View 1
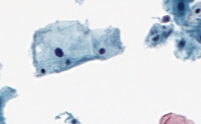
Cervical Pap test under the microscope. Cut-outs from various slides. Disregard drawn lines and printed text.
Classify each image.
Gardnerella vaginalis. Category: organism.
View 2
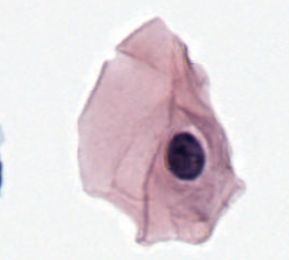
Superficial squamous cell(s). Category: normal cellular component.
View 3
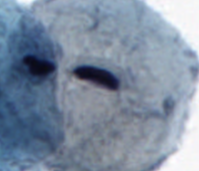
Interpretation: superficial squamous cell(s).
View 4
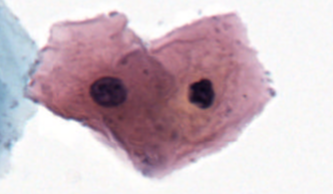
This shows superficial squamous cell(s).
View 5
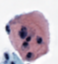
Seen here: superficial squamous cell(s) (category: normal cellular component).